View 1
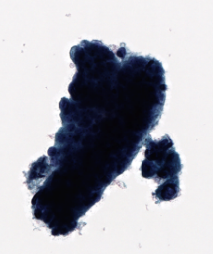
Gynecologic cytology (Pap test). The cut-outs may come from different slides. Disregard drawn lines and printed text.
This shows adenocarcinoma, NOS.
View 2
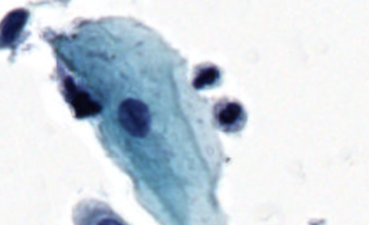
Seen here: intermediate squamous cell(s) (category: normal cellular component).
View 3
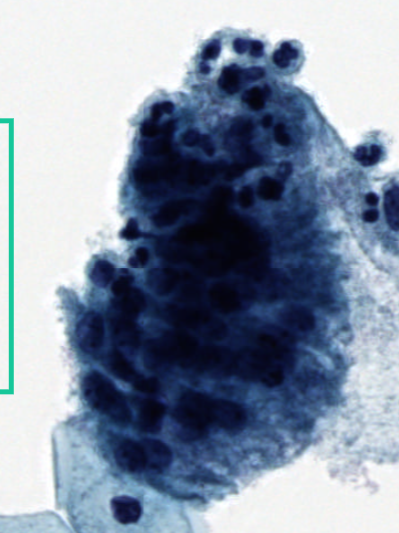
The finding here is endocervical glandular cell(s).
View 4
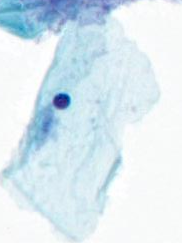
This shows intermediate squamous cell(s).
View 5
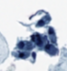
Seen here: endocervical glandular cell(s) (category: normal cellular component).
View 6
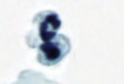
Read as polymorphonuclear neutrophil(s).